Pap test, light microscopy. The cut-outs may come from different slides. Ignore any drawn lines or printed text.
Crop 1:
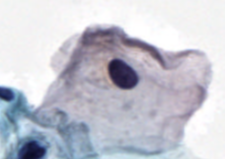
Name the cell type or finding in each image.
Superficial squamous cell(s). Category: normal cellular component.
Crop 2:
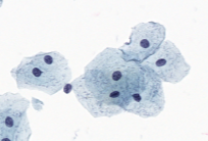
Seen here: intermediate squamous cell(s) (category: normal cellular component).